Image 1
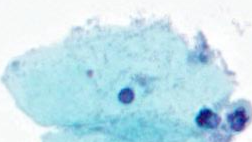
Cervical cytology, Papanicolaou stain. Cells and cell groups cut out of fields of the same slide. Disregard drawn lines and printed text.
Interpretation: superficial squamous cell(s).
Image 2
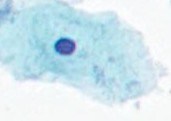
Seen here: superficial squamous cell(s) (category: normal cellular component).
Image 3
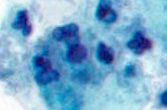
Polymorphonuclear neutrophil(s).
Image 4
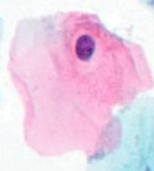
Superficial squamous cell(s). Category: normal cellular component.
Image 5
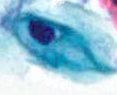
Seen here: ASC-US (category: epithelial cell abnormality, squamous).